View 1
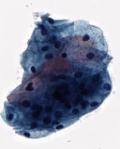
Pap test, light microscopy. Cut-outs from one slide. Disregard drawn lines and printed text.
Interpretation: atypical squamous cells of undetermined significance (ASC-US).
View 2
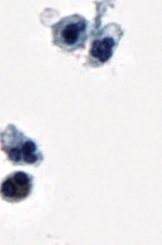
This shows polymorphonuclear neutrophil(s).
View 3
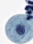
Read as parabasal cell(s).
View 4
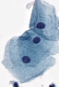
Interpretation: intermediate squamous cell(s).
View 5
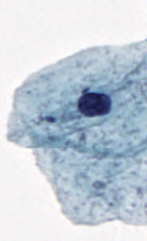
Seen here: intermediate squamous cell(s) (category: normal cellular component).